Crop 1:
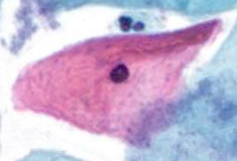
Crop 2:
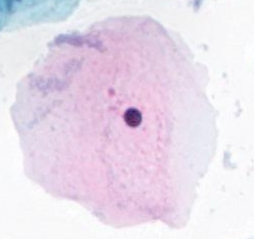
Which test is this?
Cervical Pap test under the microscope.
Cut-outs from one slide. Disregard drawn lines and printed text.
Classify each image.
Crop 1: superficial squamous cell(s)
Crop 2: superficial squamous cell(s)